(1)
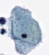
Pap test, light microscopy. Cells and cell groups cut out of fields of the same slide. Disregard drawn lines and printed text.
Finding: intermediate squamous cell(s)
Category: normal cellular component
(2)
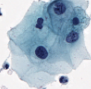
Finding: atypical squamous cells of undetermined significance (ASC-US)
Category: epithelial cell abnormality, squamous
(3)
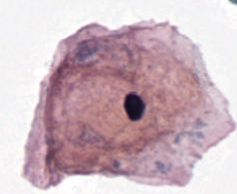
Finding: superficial squamous cell(s)
Category: normal cellular component